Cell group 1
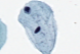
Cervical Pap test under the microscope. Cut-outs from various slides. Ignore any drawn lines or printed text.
Seen here: superficial squamous cell(s) (category: normal cellular component).
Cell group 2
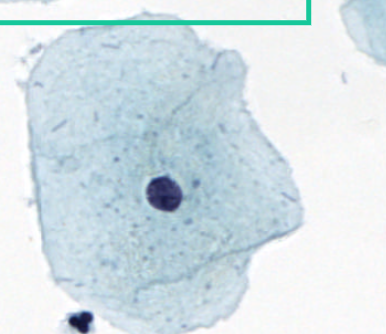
Intermediate squamous cell(s). Category: normal cellular component.
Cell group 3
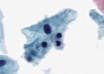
Read as Gardnerella vaginalis.